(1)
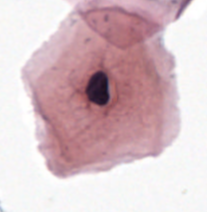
Cervical cytology, Papanicolaou stain.
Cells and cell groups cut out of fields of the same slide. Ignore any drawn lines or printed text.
The finding here is superficial squamous cell(s).
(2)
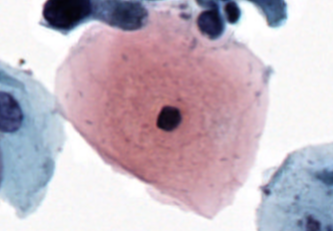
The finding here is superficial squamous cell(s).
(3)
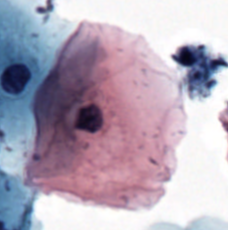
Read as superficial squamous cell(s).
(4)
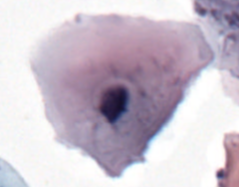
The finding here is superficial squamous cell(s).
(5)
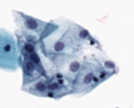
ASC-US. Category: epithelial cell abnormality, squamous.